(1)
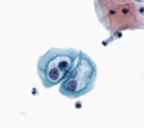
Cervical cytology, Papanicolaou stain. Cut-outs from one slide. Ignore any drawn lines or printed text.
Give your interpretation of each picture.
Read as low-grade squamous intraepithelial lesion (LSIL).
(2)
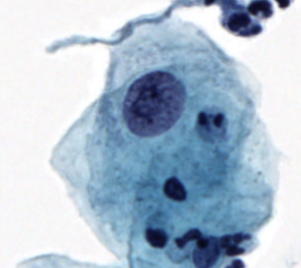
Read as low-grade squamous intraepithelial lesion (LSIL).
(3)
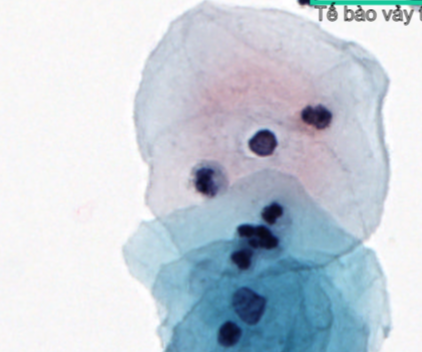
Seen here: superficial squamous cell(s) (category: normal cellular component).
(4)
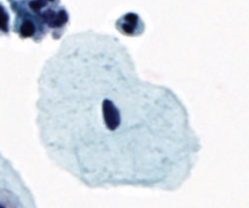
Seen here: intermediate squamous cell(s) (category: normal cellular component).
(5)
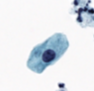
Low-grade squamous intraepithelial lesion (LSIL).
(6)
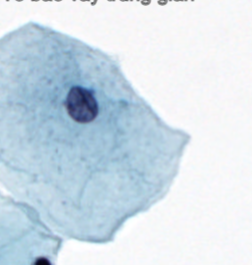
Seen here: intermediate squamous cell(s) (category: normal cellular component).
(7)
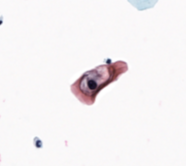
Low-grade squamous intraepithelial lesion (LSIL). Category: epithelial cell abnormality, squamous.
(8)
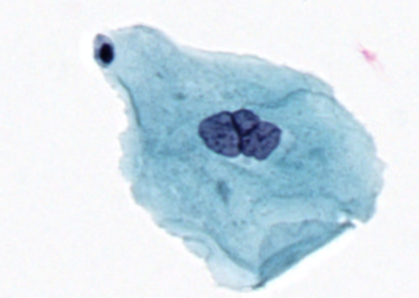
This shows ASC-US.